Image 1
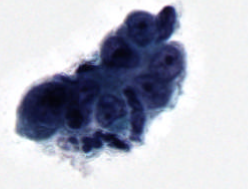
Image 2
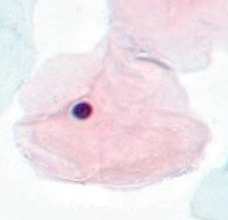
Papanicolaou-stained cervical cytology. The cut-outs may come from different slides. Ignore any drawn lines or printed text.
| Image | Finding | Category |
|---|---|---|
| 1 | adenocarcinoma, NOS | epithelial cell abnormality, glandular |
| 2 | superficial squamous cell(s) | normal cellular component |